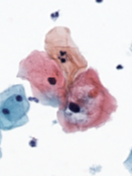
Gynecologic cytology (Pap test).
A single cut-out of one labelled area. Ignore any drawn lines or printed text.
The finding here is LSIL.